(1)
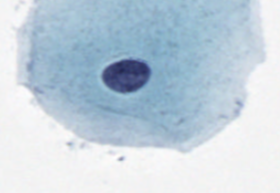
Pap test, light microscopy.
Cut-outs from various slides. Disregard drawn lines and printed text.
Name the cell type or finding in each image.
Seen here: intermediate squamous cell(s) (category: normal cellular component).
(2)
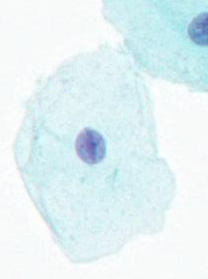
The finding here is intermediate squamous cell(s).
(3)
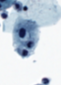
Squamous metaplasia. Category: non-neoplastic finding.
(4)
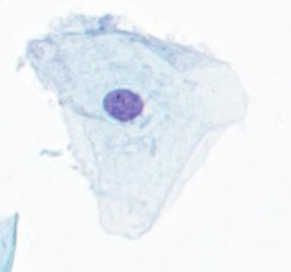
Intermediate squamous cell(s).